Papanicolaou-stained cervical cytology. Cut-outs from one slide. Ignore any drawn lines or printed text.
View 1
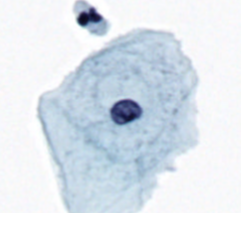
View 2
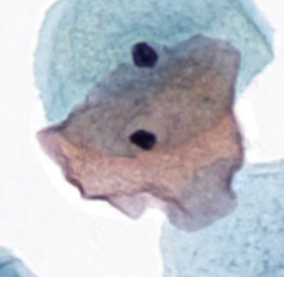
View 1: intermediate squamous cell(s)
View 2: superficial squamous cell(s)